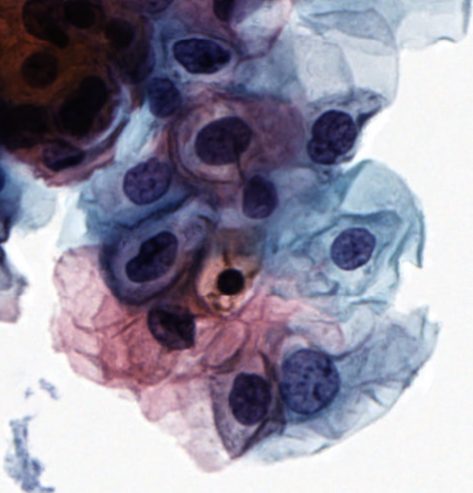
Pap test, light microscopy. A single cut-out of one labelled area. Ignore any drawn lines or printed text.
This shows low-grade squamous intraepithelial lesion (LSIL).